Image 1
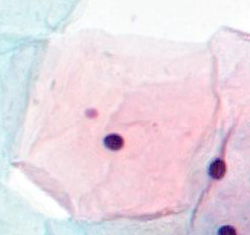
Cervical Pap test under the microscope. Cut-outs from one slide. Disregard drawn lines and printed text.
Finding: superficial squamous cell(s)
Category: normal cellular component
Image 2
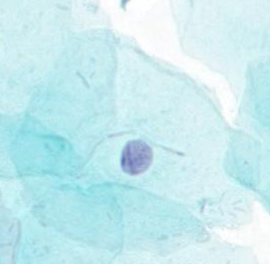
Finding: intermediate squamous cell(s)
Category: normal cellular component
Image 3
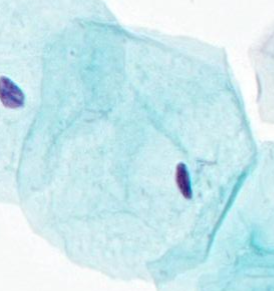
Finding: intermediate squamous cell(s)
Category: normal cellular component
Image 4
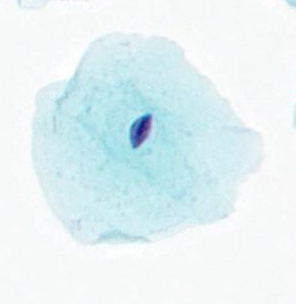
Finding: intermediate squamous cell(s)
Category: normal cellular component
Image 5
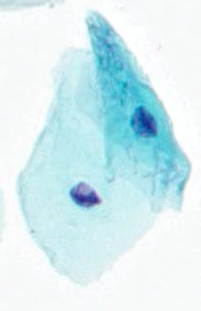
Finding: intermediate squamous cell(s)
Category: normal cellular component